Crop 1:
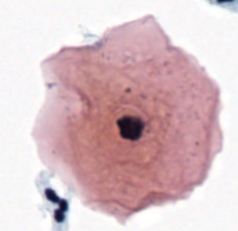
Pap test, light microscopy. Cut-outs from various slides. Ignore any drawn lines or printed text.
Finding: superficial squamous cell(s)
Category: normal cellular component
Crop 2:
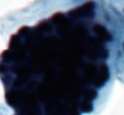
Finding: neutrophil(s)
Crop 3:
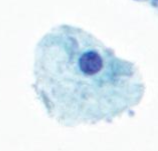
Finding: intermediate squamous cell(s)
Category: normal cellular component